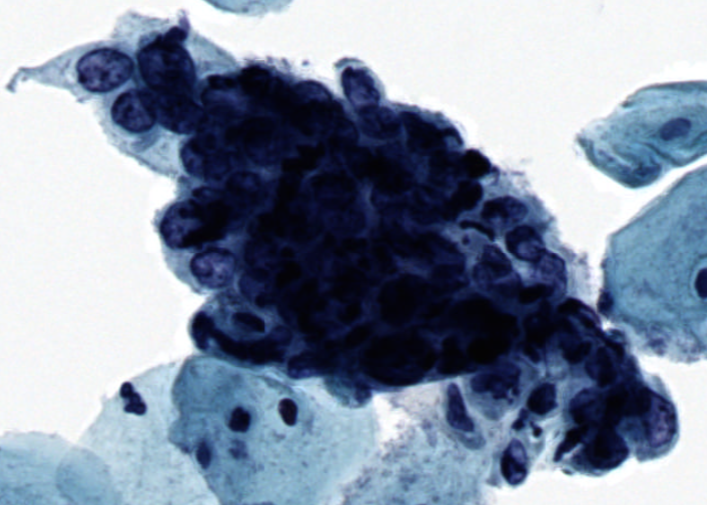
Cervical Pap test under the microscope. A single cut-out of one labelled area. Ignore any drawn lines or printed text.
{"finding": "ASC-H", "category": "epithelial cell abnormality, squamous"}